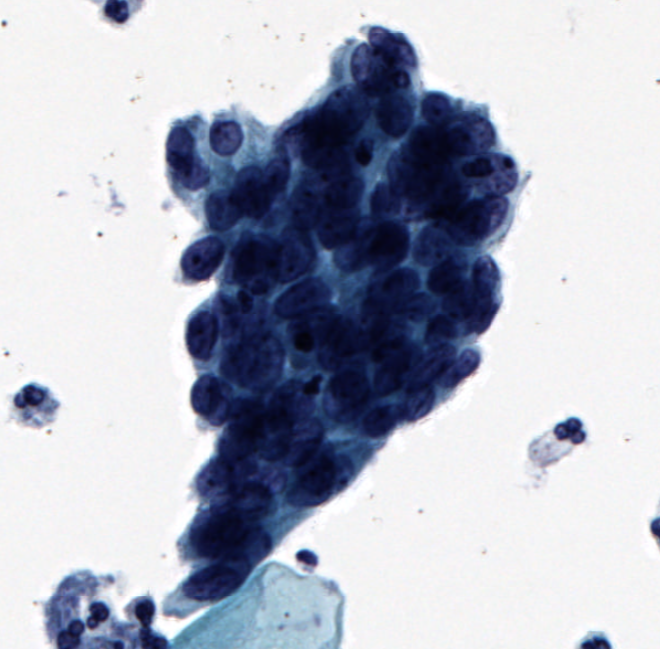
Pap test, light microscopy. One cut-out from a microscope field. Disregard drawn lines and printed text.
Finding: ASC-H
Category: epithelial cell abnormality, squamous